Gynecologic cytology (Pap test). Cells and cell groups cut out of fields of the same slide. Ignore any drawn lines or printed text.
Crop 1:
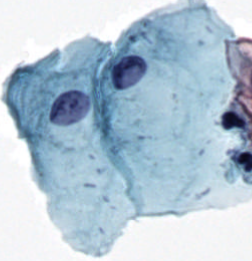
Seen here: intermediate squamous cell(s) (category: normal cellular component).
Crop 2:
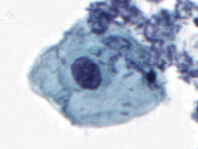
Read as intermediate squamous cell(s).
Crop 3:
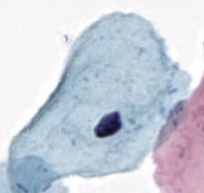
Read as superficial squamous cell(s).
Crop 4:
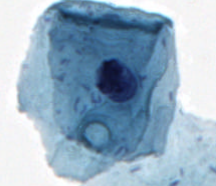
This shows intermediate squamous cell(s).
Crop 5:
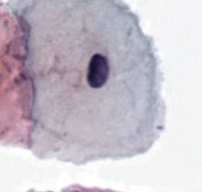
Read as superficial squamous cell(s).